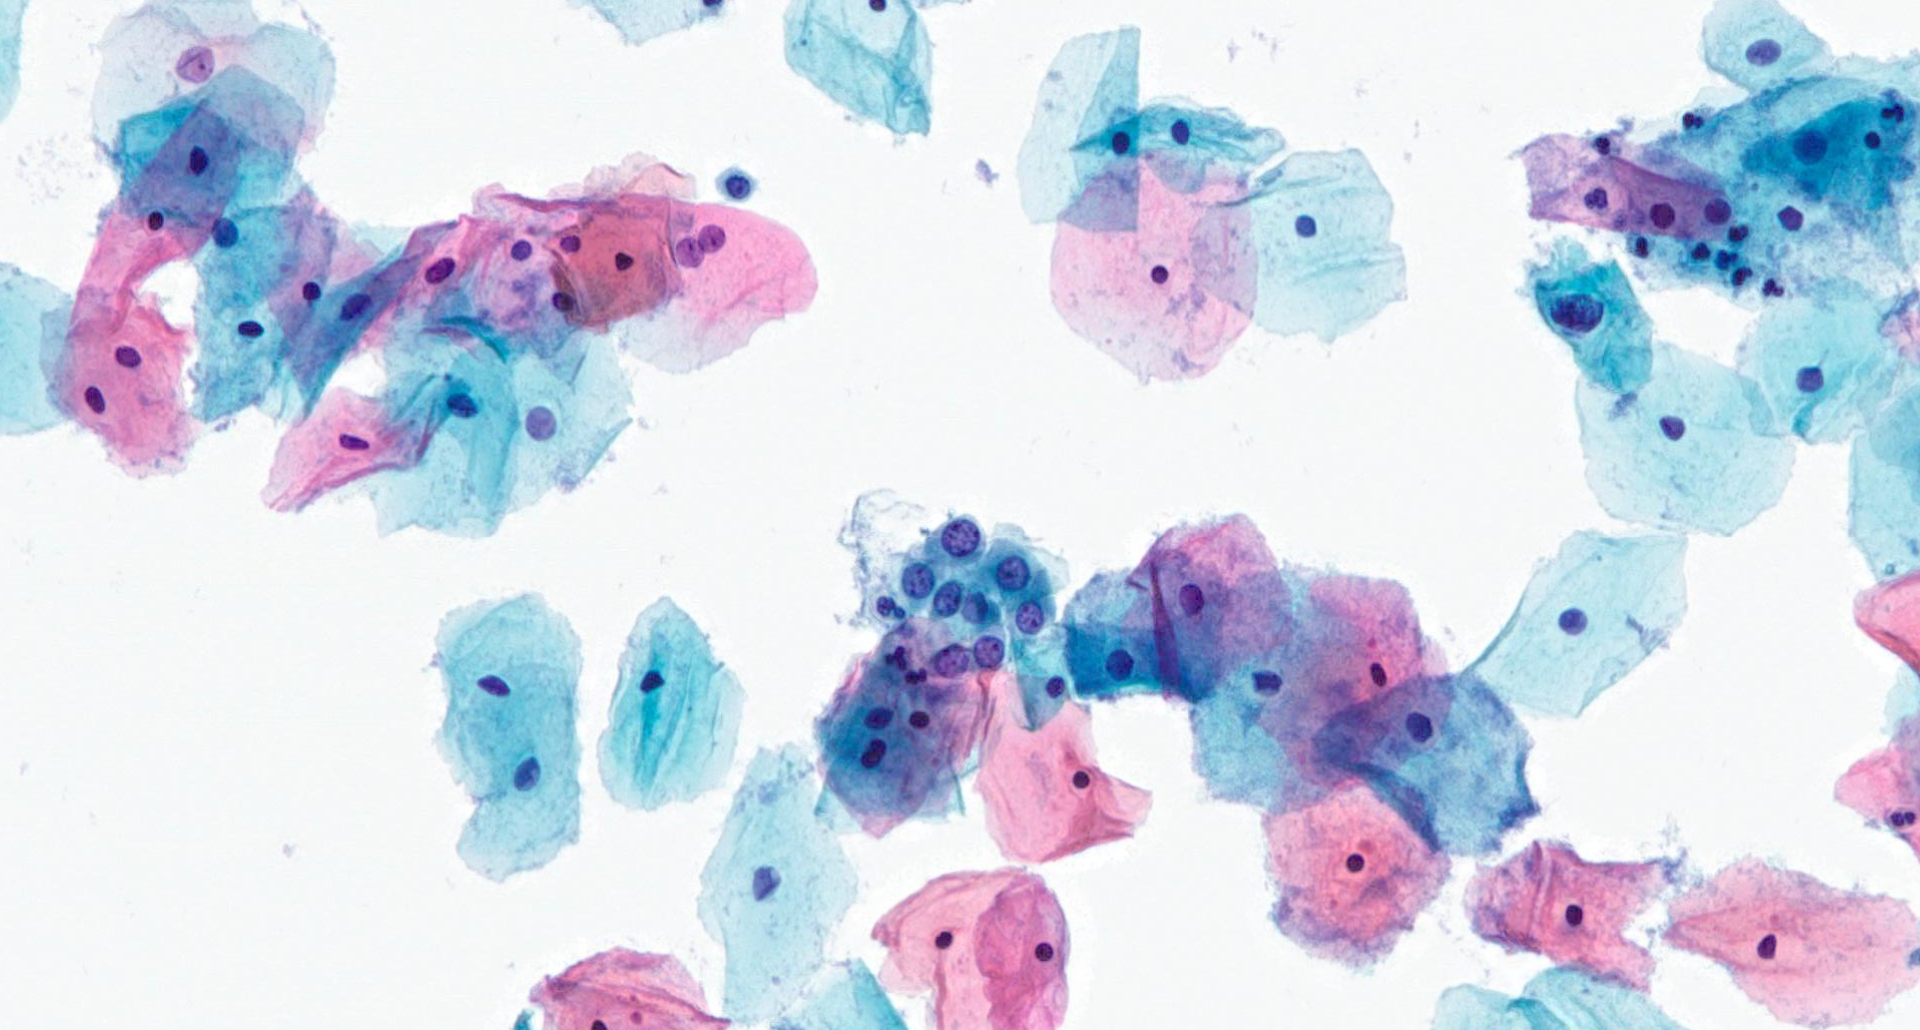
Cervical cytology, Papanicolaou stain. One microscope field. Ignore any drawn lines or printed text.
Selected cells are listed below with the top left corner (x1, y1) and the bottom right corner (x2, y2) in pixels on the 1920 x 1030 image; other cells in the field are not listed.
Intermediate squamous cell(s) at x1=404, y1=570, x2=607, y2=895
Squamous metaplasia at x1=839, y1=473, x2=1087, y2=719
Superficial squamous cell(s) at x1=977, y1=22, x2=1442, y2=397
Intermediate squamous cell(s) at x1=1419, y1=496, x2=1712, y2=728
Atypical squamous cells of undetermined significance (ASC-US) at x1=1509, y1=205, x2=1672, y2=403